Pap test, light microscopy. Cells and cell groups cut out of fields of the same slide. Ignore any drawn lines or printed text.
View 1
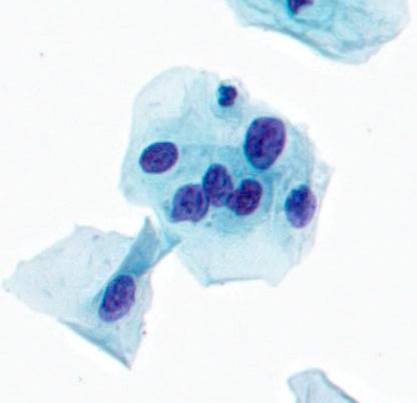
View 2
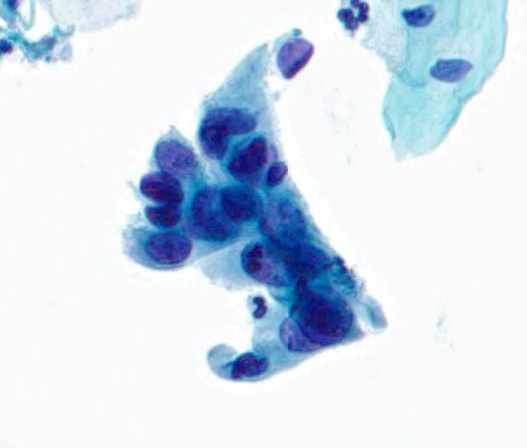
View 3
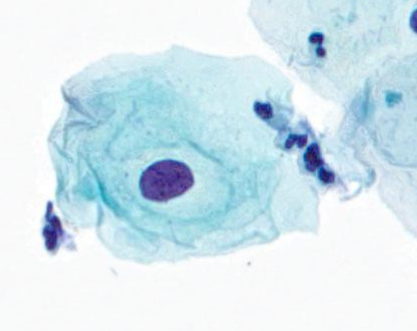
{"view_1": "LSIL", "view_2": "HSIL", "view_3": "LSIL"}